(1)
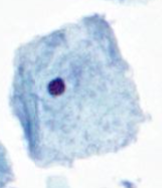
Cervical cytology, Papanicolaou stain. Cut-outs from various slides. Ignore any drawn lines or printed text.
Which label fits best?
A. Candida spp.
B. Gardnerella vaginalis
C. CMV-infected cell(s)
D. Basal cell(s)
B. Gardnerella vaginalis
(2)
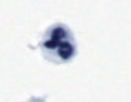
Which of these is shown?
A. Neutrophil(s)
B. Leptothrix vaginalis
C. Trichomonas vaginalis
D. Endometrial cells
A. Neutrophil(s)